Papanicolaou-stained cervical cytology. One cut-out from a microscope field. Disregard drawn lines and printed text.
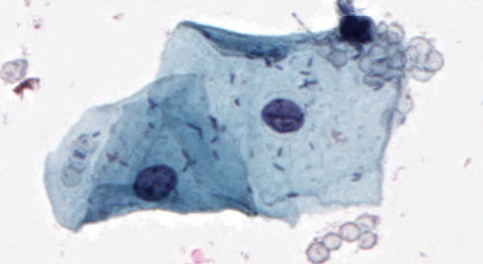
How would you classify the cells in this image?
Seen here: intermediate squamous cell(s) (category: normal cellular component).